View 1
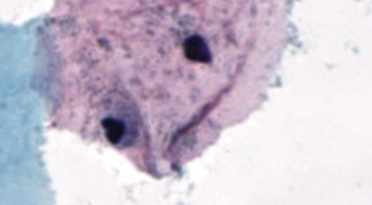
Pap test, light microscopy.
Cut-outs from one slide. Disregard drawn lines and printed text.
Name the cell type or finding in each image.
Interpretation: superficial squamous cell(s).
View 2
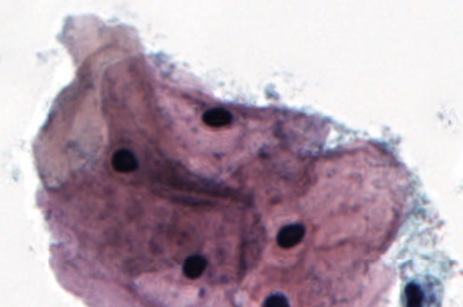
Superficial squamous cell(s). Category: normal cellular component.
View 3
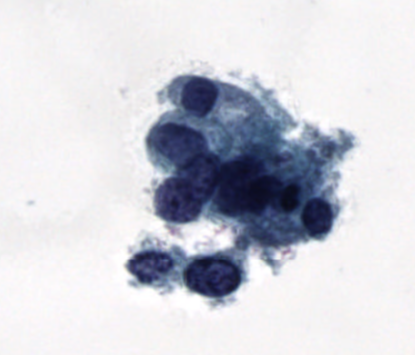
Interpretation: atypical endocervical cells, favor neoplastic.
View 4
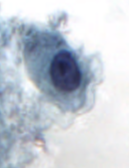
Squamous metaplasia.
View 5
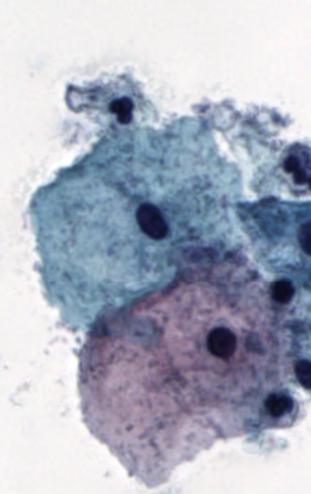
Seen here: superficial squamous cell(s) (category: normal cellular component).